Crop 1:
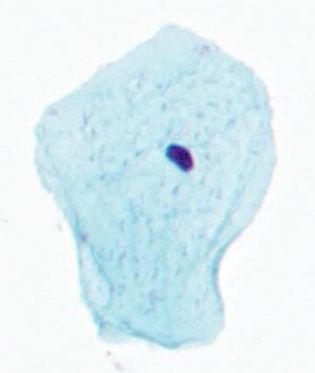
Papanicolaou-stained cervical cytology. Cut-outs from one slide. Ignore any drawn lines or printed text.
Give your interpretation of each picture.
Superficial squamous cell(s). Category: normal cellular component.
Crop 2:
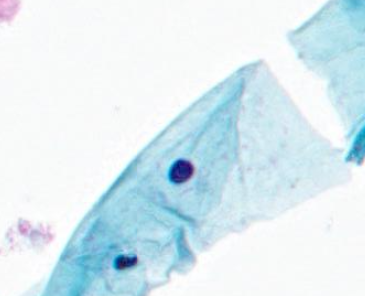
Interpretation: superficial squamous cell(s).
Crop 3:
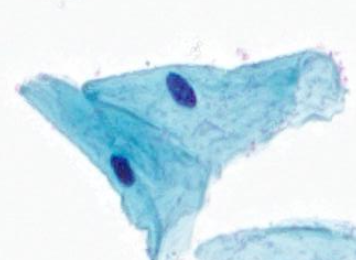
Superficial squamous cell(s). Category: normal cellular component.
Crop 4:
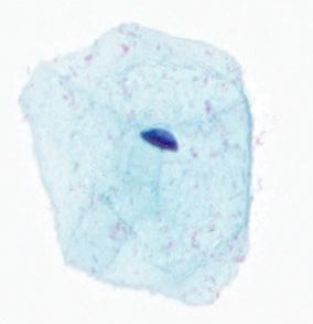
Interpretation: superficial squamous cell(s).
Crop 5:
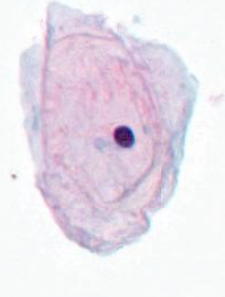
Superficial squamous cell(s). Category: normal cellular component.
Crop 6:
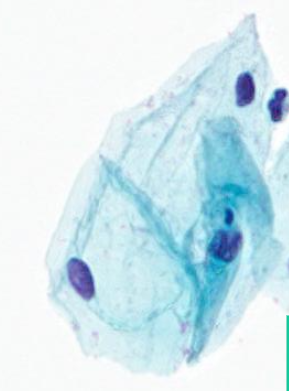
Seen here: superficial squamous cell(s) (category: normal cellular component).